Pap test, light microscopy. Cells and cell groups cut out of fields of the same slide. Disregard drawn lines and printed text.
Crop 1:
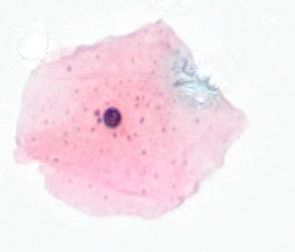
Finding: superficial squamous cell(s)
Category: normal cellular component
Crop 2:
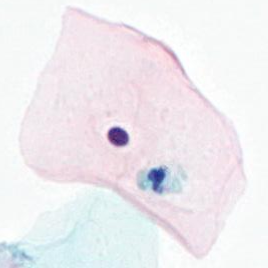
Finding: superficial squamous cell(s)
Category: normal cellular component
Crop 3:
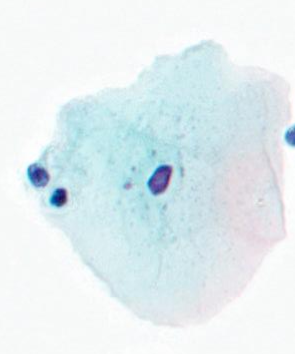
Finding: superficial squamous cell(s)
Category: normal cellular component
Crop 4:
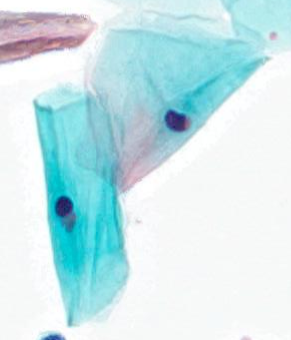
Finding: superficial squamous cell(s)
Category: normal cellular component
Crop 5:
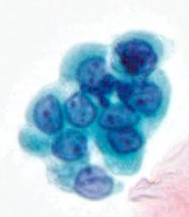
Finding: HSIL
Category: epithelial cell abnormality, squamous